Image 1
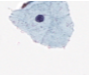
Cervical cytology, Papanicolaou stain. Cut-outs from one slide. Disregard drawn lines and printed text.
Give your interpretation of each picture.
Read as intermediate squamous cell(s).
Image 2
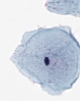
Read as intermediate squamous cell(s).
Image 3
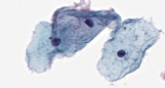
Intermediate squamous cell(s).
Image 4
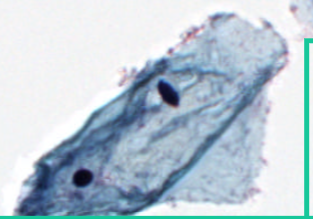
Read as intermediate squamous cell(s).